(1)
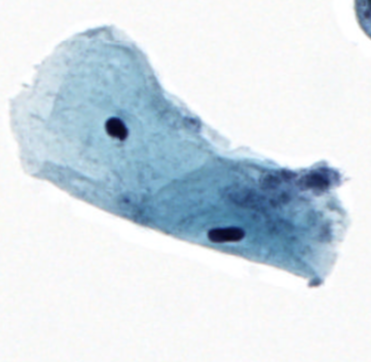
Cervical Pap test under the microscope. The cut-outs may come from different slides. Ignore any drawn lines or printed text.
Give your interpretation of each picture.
The finding here is superficial squamous cell(s).
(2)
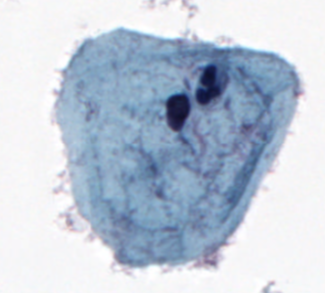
Superficial squamous cell(s).
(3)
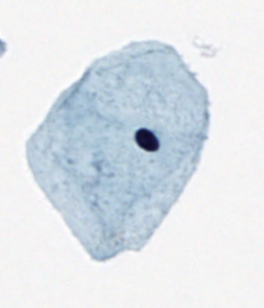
Superficial squamous cell(s). Category: normal cellular component.
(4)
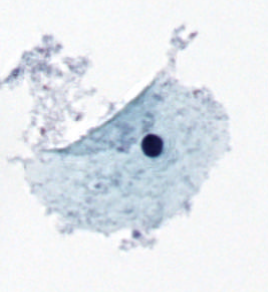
The finding here is intermediate squamous cell(s).
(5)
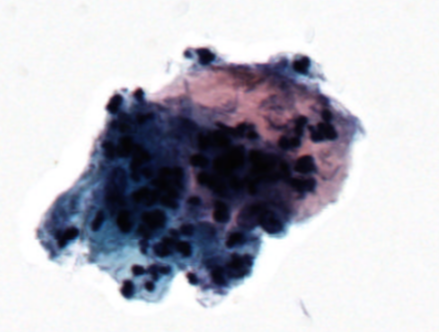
The finding here is neutrophil(s).
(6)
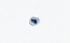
This shows neutrophil(s).
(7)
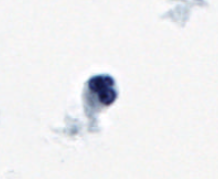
The finding here is neutrophil(s).
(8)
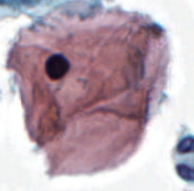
Read as superficial squamous cell(s).